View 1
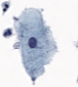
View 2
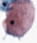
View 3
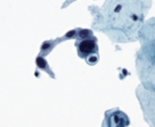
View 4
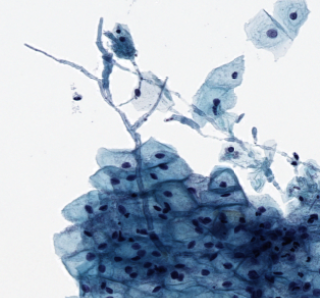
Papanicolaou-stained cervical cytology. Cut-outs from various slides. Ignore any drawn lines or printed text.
View 1: intermediate squamous cell(s)
View 2: superficial squamous cell(s)
View 3: atypical squamous cells, cannot exclude HSIL (ASC-H)
View 4: Candida spp.